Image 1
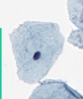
Cervical Pap test under the microscope.
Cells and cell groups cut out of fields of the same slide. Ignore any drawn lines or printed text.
Finding: intermediate squamous cell(s)
Category: normal cellular component
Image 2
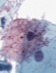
Finding: superficial squamous cell(s)
Category: normal cellular component
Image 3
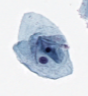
Finding: intermediate squamous cell(s)
Category: normal cellular component
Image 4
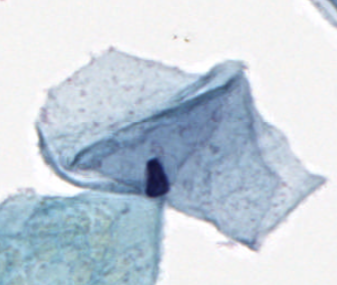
Finding: superficial squamous cell(s)
Category: normal cellular component
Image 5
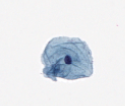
Finding: intermediate squamous cell(s)
Category: normal cellular component